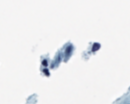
Papanicolaou-stained cervical cytology.
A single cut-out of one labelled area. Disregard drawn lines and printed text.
Interpretation: Trichomonas vaginalis.